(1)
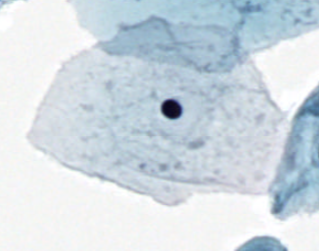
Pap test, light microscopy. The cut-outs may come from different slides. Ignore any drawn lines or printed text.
This shows superficial squamous cell(s).
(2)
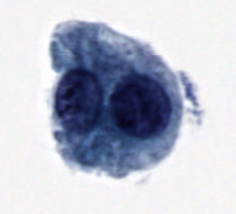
The finding here is atypical squamous cells, cannot exclude HSIL (ASC-H).
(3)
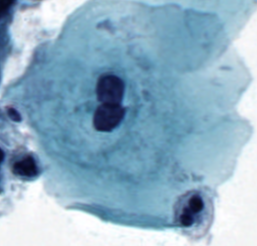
Seen here: superficial squamous cell(s) (category: normal cellular component).